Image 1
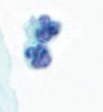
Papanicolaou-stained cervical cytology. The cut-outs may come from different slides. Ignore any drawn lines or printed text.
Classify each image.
This shows neutrophil(s).
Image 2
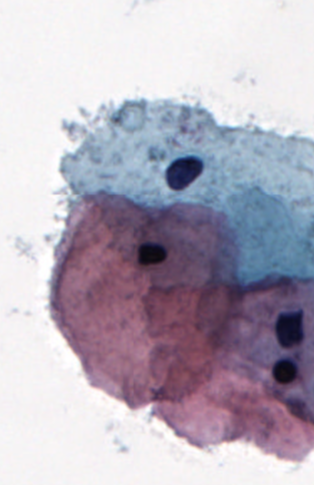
The finding here is superficial squamous cell(s).
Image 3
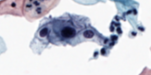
The finding here is low-grade squamous intraepithelial lesion (LSIL).
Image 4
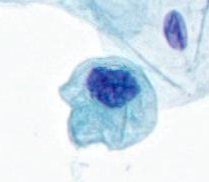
This shows atypical squamous cells of undetermined significance (ASC-US).
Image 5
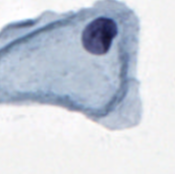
Seen here: intermediate squamous cell(s) (category: normal cellular component).
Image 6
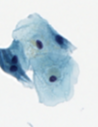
Superficial squamous cell(s). Category: normal cellular component.